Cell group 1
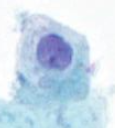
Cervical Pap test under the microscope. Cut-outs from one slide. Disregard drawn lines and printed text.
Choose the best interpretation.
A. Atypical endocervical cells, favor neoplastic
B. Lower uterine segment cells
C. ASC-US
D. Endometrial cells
C. ASC-US
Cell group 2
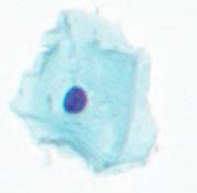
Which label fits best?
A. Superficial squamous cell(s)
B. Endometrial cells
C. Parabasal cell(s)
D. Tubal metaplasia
A. Superficial squamous cell(s)